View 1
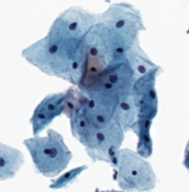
Pap test, light microscopy.
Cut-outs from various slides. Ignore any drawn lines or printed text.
Interpretation: intermediate squamous cell(s).
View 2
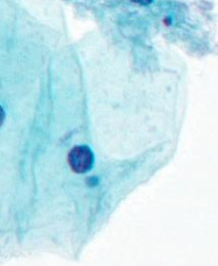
This shows superficial squamous cell(s).